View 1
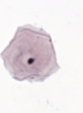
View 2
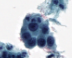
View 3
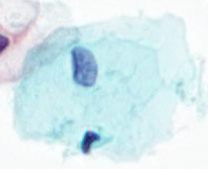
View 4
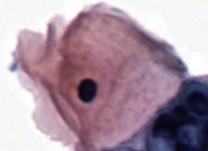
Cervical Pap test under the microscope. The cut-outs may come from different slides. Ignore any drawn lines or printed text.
View 1: superficial squamous cell(s)
View 2: HSIL
View 3: intermediate squamous cell(s)
View 4: superficial squamous cell(s)